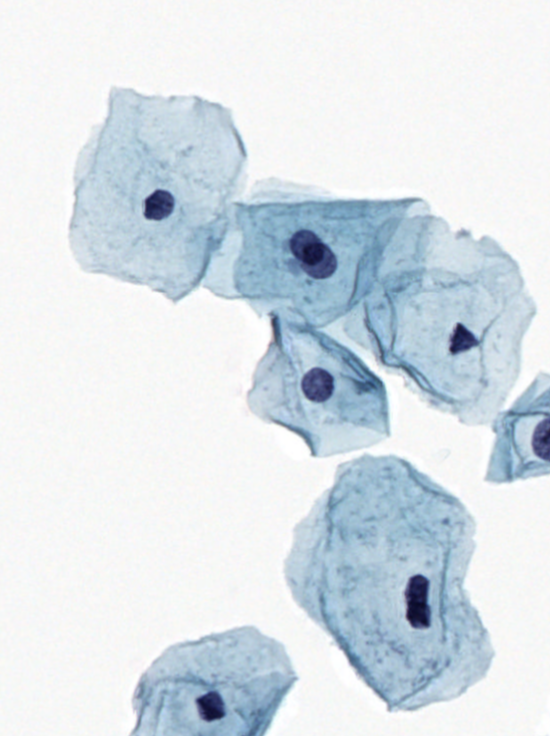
Papanicolaou-stained cervical cytology.
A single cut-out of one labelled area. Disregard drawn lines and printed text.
Interpretation: intermediate squamous cell(s).